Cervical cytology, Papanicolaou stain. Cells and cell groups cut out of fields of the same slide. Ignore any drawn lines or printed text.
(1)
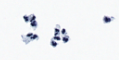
This shows polymorphonuclear neutrophil(s).
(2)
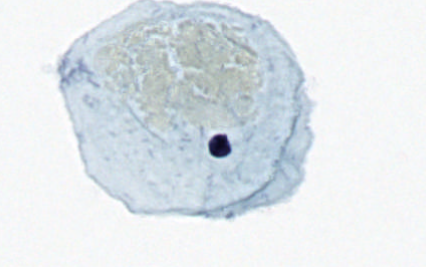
The finding here is superficial squamous cell(s).
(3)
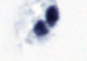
The finding here is polymorphonuclear neutrophil(s).
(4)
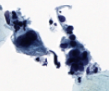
Read as HSIL.
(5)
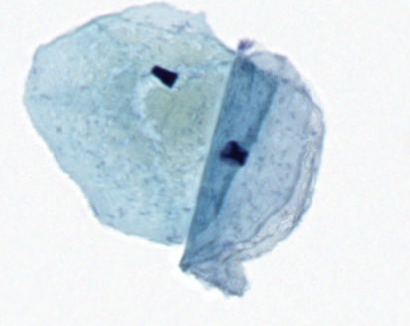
This shows superficial squamous cell(s).